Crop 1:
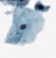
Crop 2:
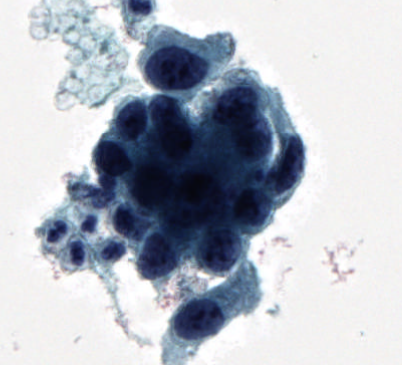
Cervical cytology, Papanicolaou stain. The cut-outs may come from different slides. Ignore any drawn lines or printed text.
Crop 1: intermediate squamous cell(s)
Crop 2: HSIL